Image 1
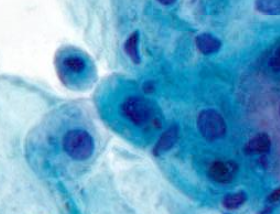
Gynecologic cytology (Pap test).
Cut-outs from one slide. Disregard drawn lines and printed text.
Finding: squamous metaplasia
Category: non-neoplastic finding
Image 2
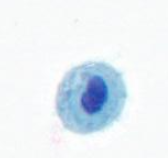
Finding: squamous metaplasia
Category: non-neoplastic finding